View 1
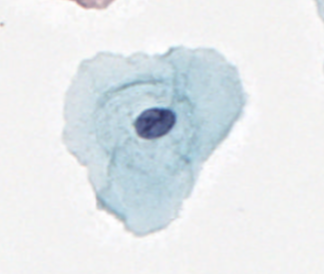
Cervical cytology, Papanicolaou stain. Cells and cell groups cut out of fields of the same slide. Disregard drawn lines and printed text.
The finding here is intermediate squamous cell(s).
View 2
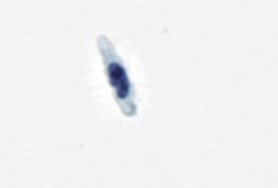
Read as endocervical cell(s).